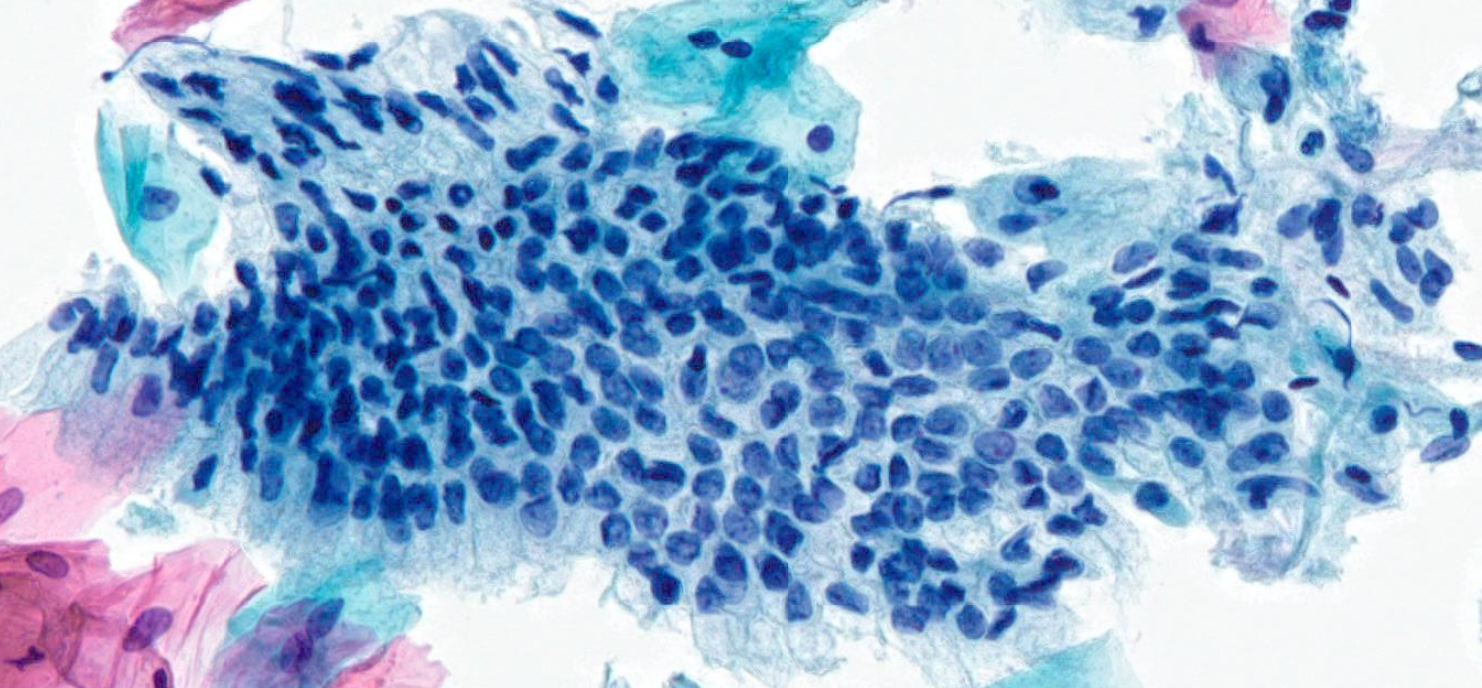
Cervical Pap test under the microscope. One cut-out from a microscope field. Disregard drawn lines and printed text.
{"finding": "endocervical cell(s)", "category": "normal cellular component"}